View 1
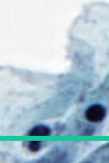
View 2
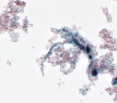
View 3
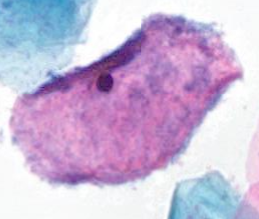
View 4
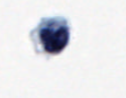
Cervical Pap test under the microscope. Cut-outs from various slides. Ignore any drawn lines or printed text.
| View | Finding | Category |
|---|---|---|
| 1 | superficial squamous cell(s) | normal cellular component |
| 2 | Candida spp. | organism |
| 3 | shift in flora suggestive of bacterial vaginosis | organism |
| 4 | neutrophil(s) | - |